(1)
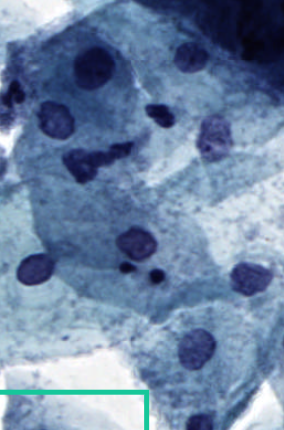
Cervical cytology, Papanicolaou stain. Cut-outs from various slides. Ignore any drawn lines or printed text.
The finding here is intermediate squamous cell(s).
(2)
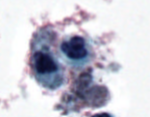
The finding here is polymorphonuclear neutrophil(s).
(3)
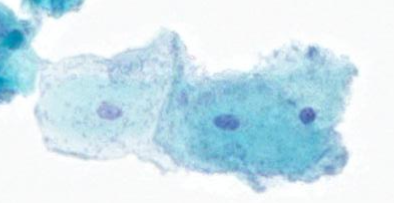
Trichomonas vaginalis. Category: organism.
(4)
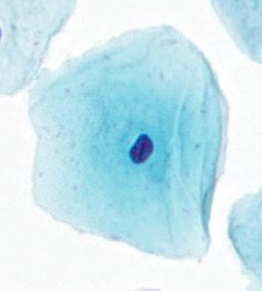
This shows superficial squamous cell(s).
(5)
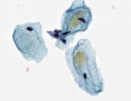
Seen here: superficial squamous cell(s) (category: normal cellular component).